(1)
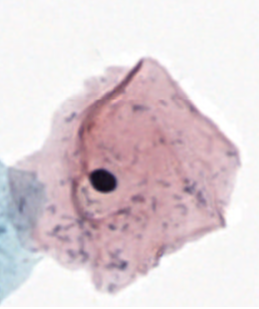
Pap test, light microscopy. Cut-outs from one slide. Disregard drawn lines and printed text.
Seen here: superficial squamous cell(s) (category: normal cellular component).
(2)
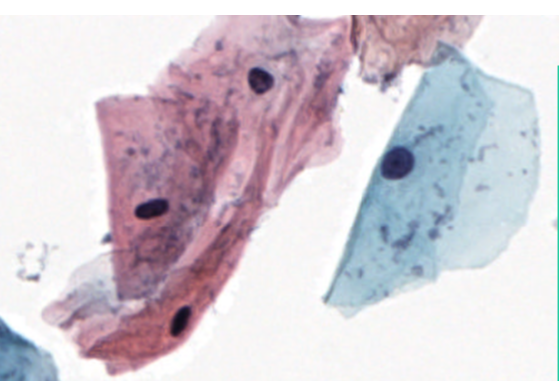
Read as superficial squamous cell(s).
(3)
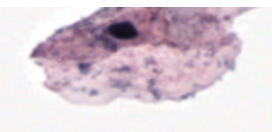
Interpretation: superficial squamous cell(s).
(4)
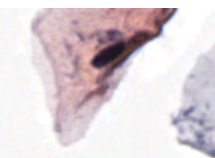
Superficial squamous cell(s). Category: normal cellular component.
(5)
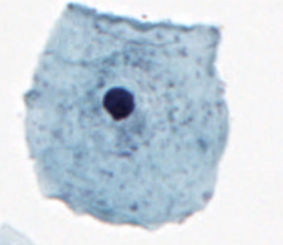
Seen here: superficial squamous cell(s) (category: normal cellular component).
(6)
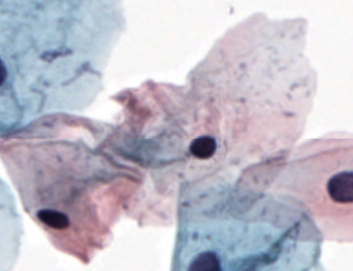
Superficial squamous cell(s).
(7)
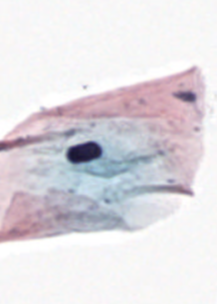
Read as superficial squamous cell(s).
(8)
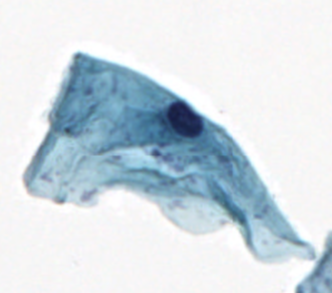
Read as superficial squamous cell(s).